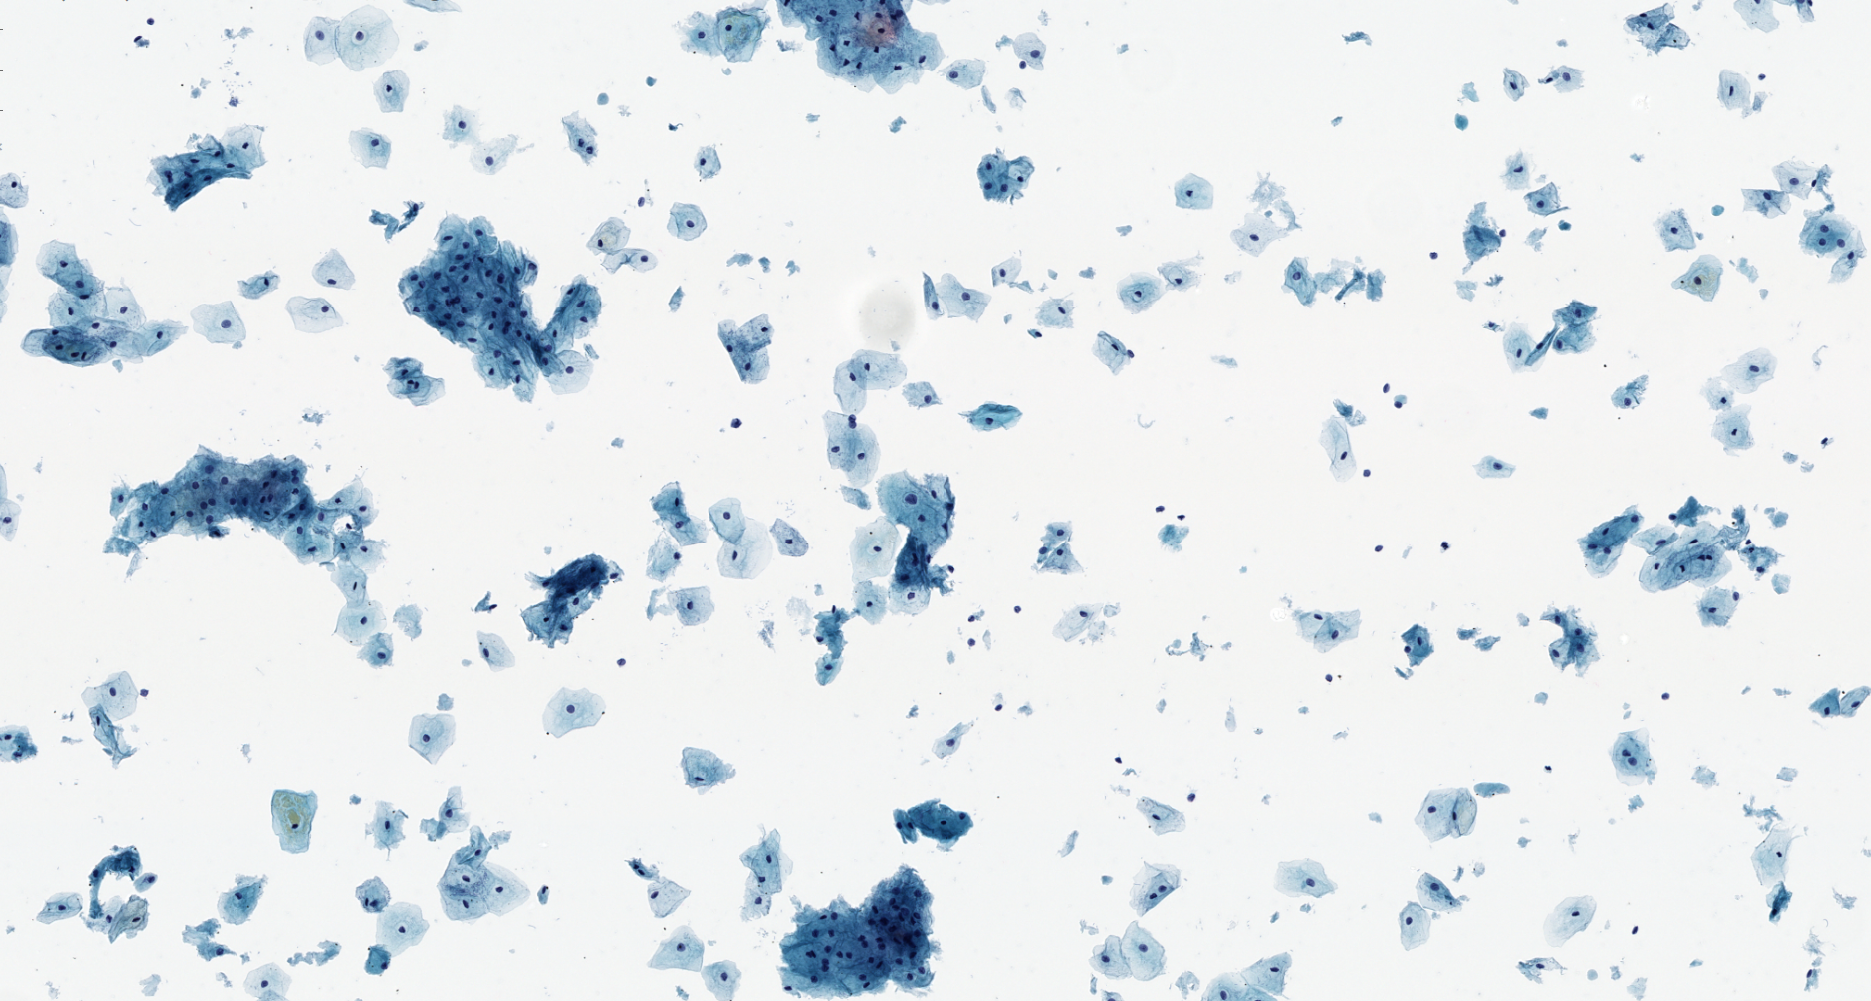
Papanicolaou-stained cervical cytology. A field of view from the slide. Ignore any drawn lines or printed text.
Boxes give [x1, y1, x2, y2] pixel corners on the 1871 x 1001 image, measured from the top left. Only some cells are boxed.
Superficial squamous cell(s) at [384, 684, 486, 786]
Superficial squamous cell(s) at [701, 474, 826, 585]
Superficial squamous cell(s) at [1372, 859, 1489, 968]